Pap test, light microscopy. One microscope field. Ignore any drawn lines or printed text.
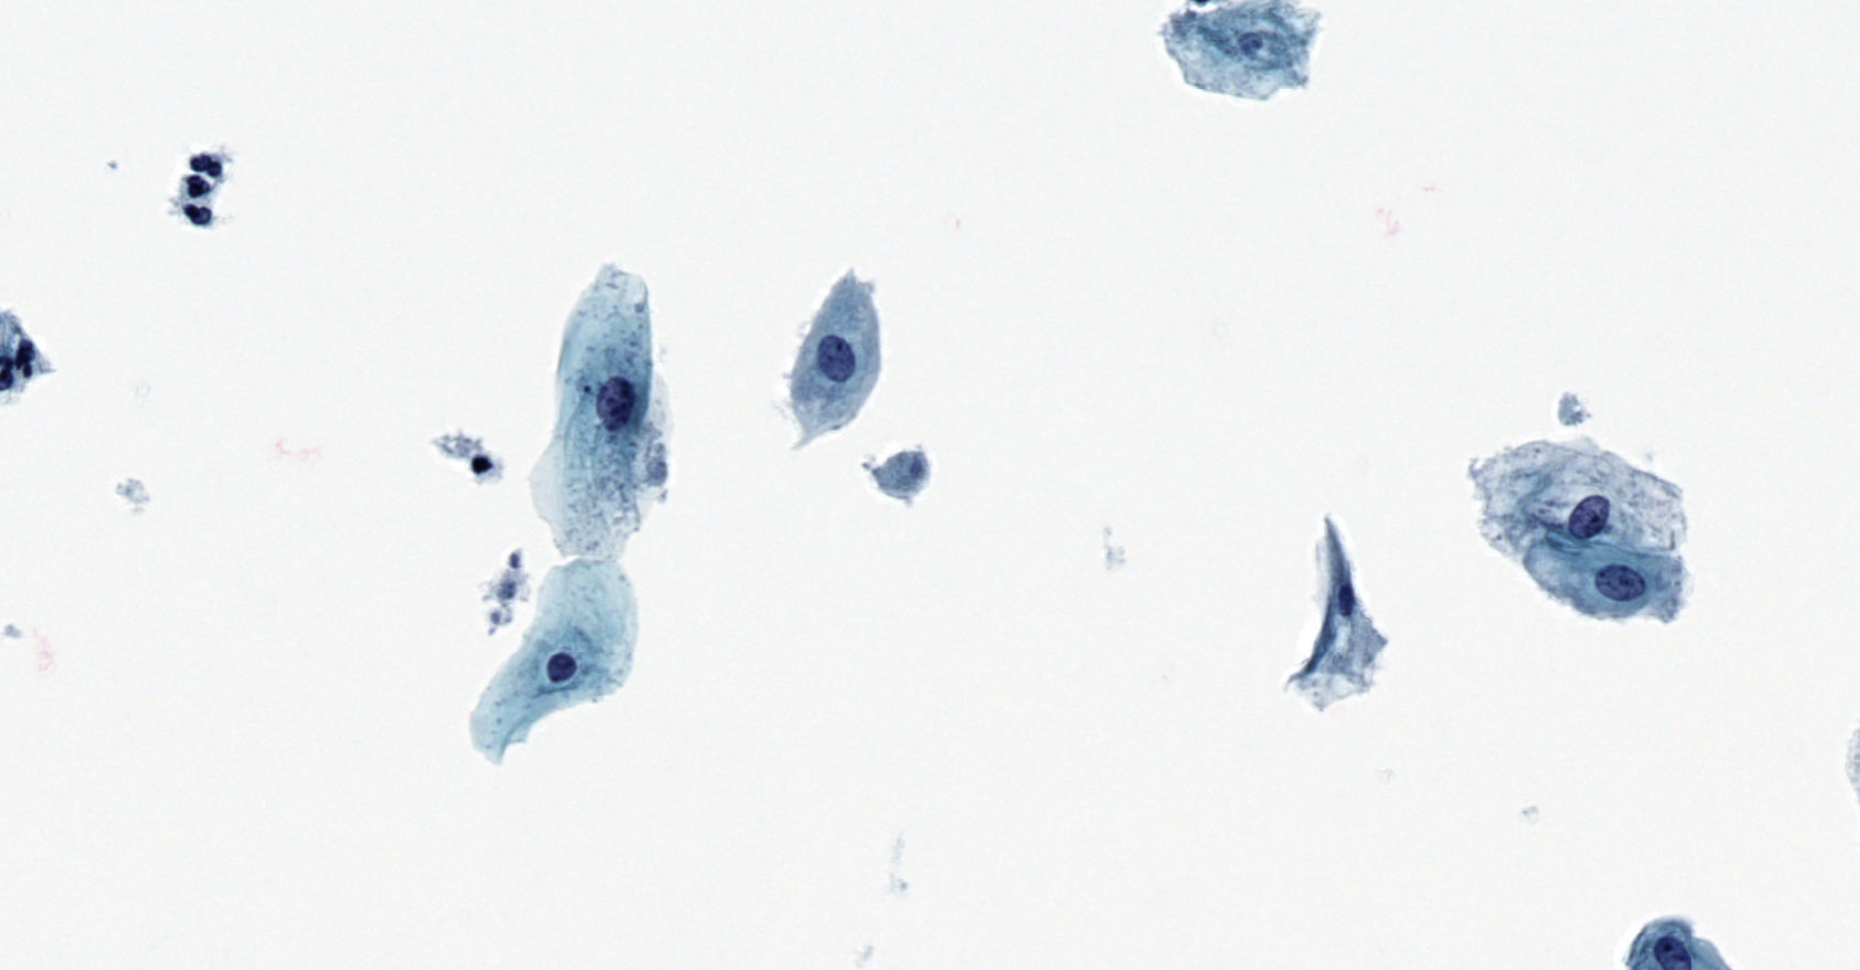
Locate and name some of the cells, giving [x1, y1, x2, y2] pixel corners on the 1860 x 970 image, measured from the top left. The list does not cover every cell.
1. Intermediate squamous cell(s): [395, 584, 690, 801]
2. Intermediate squamous cell(s): [468, 243, 732, 552]
3. Squamous metaplasia: [752, 222, 953, 469]
4. Trichomonas vaginalis: [854, 425, 957, 513]
5. Intermediate squamous cell(s): [1412, 451, 1842, 720]